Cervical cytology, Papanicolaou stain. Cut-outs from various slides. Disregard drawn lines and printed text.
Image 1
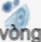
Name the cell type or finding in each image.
Read as squamous cell(s) with a perinuclear halo.
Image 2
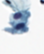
Interpretation: squamous metaplasia.
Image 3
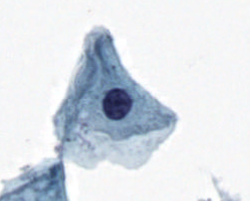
Intermediate squamous cell(s).